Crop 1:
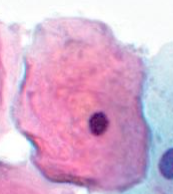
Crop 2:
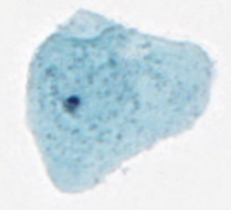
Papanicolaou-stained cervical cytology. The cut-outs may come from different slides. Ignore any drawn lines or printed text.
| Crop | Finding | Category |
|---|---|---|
| 1 | superficial squamous cell(s) | normal cellular component |
| 2 | superficial squamous cell(s) | normal cellular component |